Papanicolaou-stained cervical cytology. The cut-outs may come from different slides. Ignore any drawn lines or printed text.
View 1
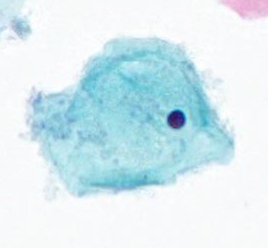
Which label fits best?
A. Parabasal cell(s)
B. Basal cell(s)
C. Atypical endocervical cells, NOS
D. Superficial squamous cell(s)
D. Superficial squamous cell(s)
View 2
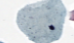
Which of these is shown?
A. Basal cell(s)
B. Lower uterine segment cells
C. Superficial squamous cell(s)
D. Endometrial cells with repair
C. Superficial squamous cell(s)